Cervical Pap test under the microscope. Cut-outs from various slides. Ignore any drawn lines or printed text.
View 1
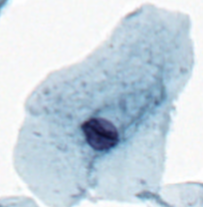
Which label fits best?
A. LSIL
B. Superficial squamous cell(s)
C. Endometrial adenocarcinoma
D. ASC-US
B. Superficial squamous cell(s)
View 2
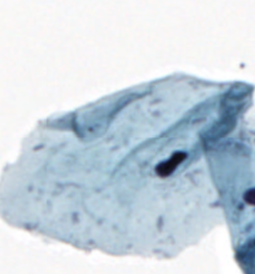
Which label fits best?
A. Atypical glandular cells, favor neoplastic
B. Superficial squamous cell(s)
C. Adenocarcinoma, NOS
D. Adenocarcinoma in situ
B. Superficial squamous cell(s)
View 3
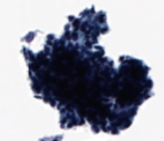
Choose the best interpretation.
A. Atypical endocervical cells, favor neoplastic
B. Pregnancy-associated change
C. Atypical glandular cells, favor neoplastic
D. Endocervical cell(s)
D. Endocervical cell(s)